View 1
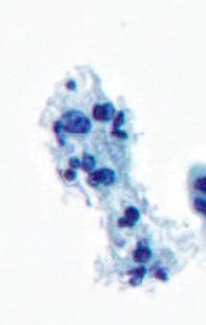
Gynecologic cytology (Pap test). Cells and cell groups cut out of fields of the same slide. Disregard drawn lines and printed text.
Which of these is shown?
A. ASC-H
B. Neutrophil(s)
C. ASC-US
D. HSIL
B. Neutrophil(s)
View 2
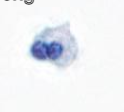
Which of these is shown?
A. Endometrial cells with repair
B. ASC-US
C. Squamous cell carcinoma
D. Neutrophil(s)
D. Neutrophil(s)
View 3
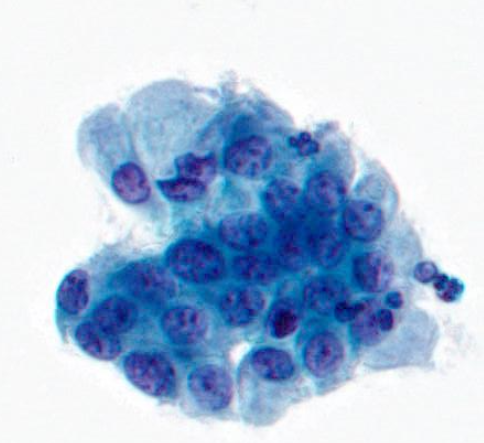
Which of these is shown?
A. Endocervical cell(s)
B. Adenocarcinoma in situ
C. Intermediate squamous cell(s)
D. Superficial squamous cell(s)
A. Endocervical cell(s)